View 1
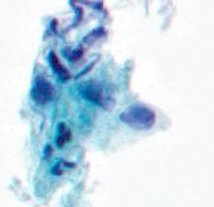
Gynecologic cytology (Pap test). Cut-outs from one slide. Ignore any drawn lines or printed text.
{"finding": "LSIL", "category": "epithelial cell abnormality, squamous"}
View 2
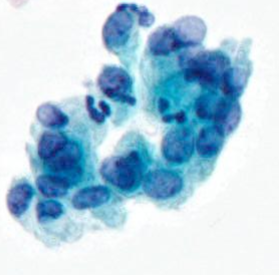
{"finding": "HSIL", "category": "epithelial cell abnormality, squamous"}